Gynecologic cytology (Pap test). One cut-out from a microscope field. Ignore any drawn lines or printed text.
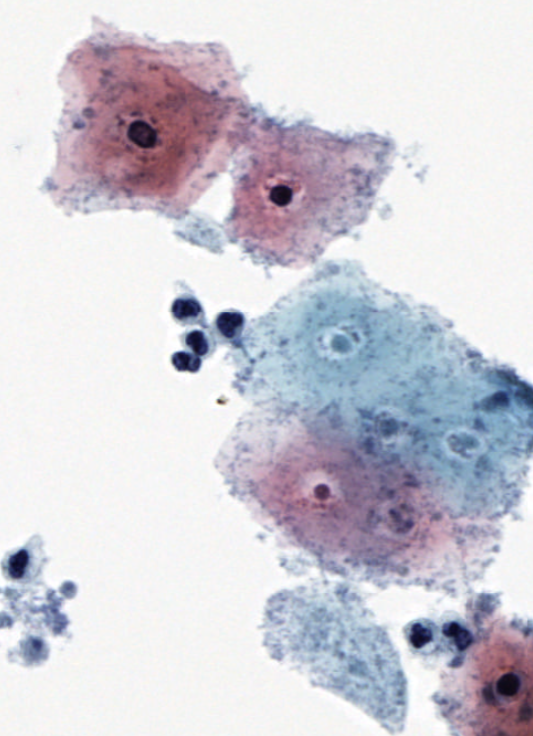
Finding: Gardnerella vaginalis (shift in flora suggestive of bacterial vaginosis)
Category: organism